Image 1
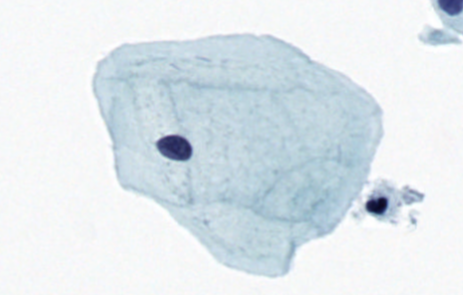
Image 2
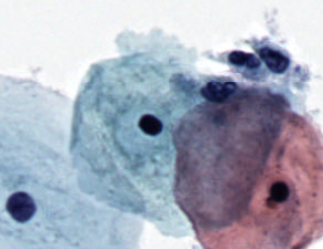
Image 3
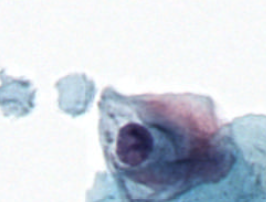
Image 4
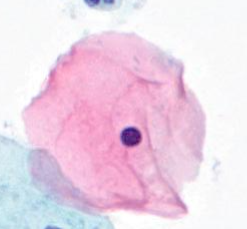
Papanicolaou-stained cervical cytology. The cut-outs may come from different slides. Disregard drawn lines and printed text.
Image 1: intermediate squamous cell(s)
Image 2: superficial squamous cell(s)
Image 3: LSIL
Image 4: superficial squamous cell(s)